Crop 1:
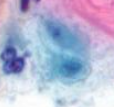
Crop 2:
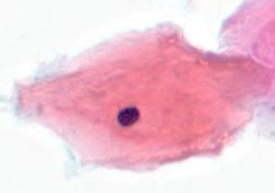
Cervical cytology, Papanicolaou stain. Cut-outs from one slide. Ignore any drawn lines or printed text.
{"crop_1": "Trichomonas vaginalis", "crop_2": "superficial squamous cell(s)"}